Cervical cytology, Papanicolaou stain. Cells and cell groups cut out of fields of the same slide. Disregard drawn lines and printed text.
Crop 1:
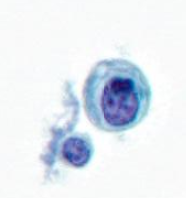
{"finding": "HSIL", "category": "epithelial cell abnormality, squamous"}
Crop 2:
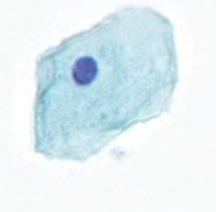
{"finding": "ASC-US", "category": "epithelial cell abnormality, squamous"}
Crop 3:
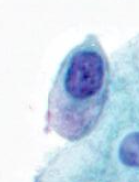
{"finding": "HSIL", "category": "epithelial cell abnormality, squamous"}